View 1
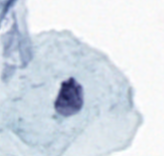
Cervical Pap test under the microscope.
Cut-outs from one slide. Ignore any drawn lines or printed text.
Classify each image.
Intermediate squamous cell(s).
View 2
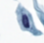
This shows ASC-US.
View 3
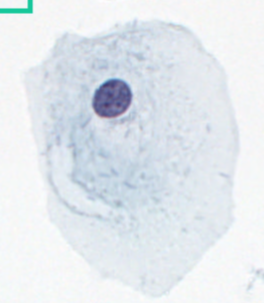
Read as intermediate squamous cell(s).
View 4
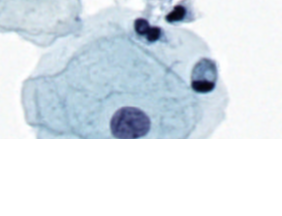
Intermediate squamous cell(s).
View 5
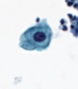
LSIL.
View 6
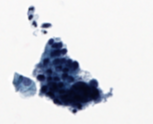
ASC-H. Category: epithelial cell abnormality, squamous.